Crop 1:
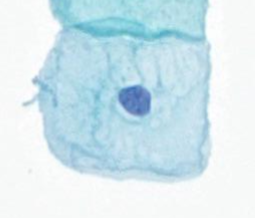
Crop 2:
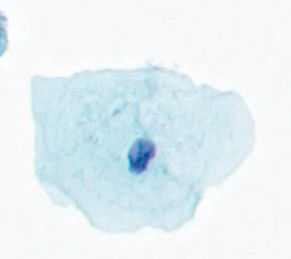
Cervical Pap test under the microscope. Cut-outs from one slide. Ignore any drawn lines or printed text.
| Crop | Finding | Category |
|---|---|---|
| 1 | intermediate squamous cell(s) | normal cellular component |
| 2 | intermediate squamous cell(s) | normal cellular component |